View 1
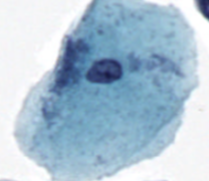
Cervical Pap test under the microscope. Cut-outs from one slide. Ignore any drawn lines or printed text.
Finding: intermediate squamous cell(s)
Category: normal cellular component
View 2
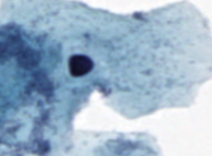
Finding: superficial squamous cell(s)
Category: normal cellular component